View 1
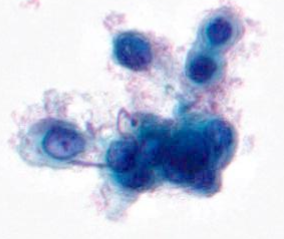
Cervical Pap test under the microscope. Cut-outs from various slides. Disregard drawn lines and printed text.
{"finding": "HSIL", "category": "epithelial cell abnormality, squamous"}
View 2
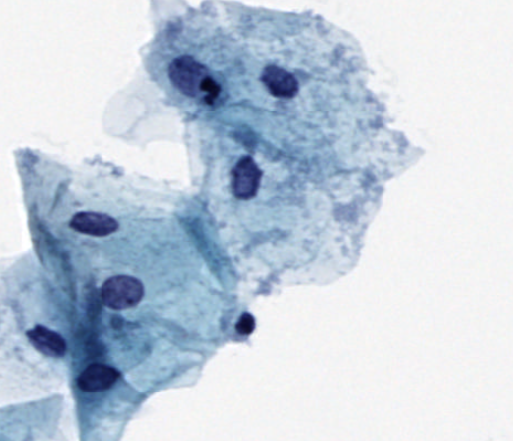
{"finding": "intermediate squamous cell(s)", "category": "normal cellular component"}